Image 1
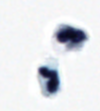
Cervical cytology, Papanicolaou stain.
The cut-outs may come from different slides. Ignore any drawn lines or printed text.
This shows neutrophil(s).
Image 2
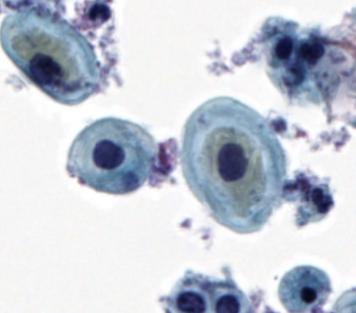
Parabasal cell(s). Category: normal cellular component.
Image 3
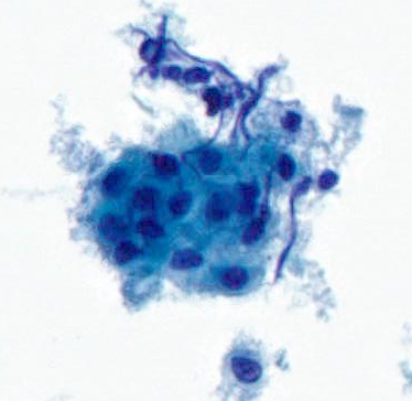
Parabasal cell(s). Category: normal cellular component.
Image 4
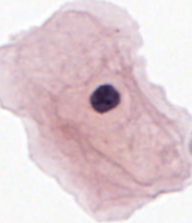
Read as superficial squamous cell(s).
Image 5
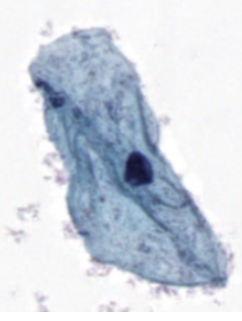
This shows intermediate squamous cell(s).